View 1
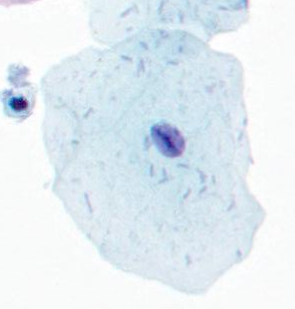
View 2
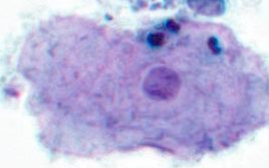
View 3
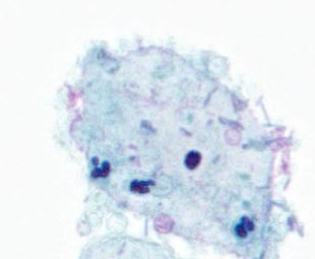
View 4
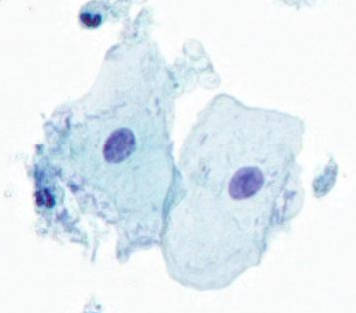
Cervical Pap test under the microscope.
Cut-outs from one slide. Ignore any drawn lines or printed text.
View 1: intermediate squamous cell(s)
View 2: Gardnerella vaginalis
View 3: superficial squamous cell(s)
View 4: intermediate squamous cell(s)